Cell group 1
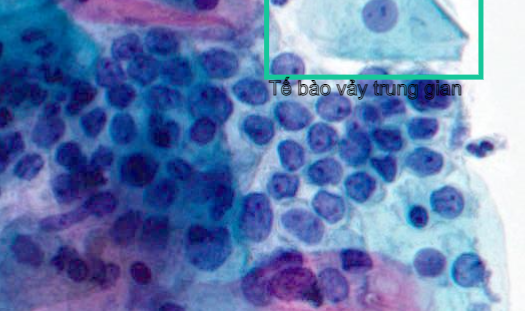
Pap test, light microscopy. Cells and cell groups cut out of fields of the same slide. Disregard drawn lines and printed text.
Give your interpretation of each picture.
The finding here is endocervical cell(s).
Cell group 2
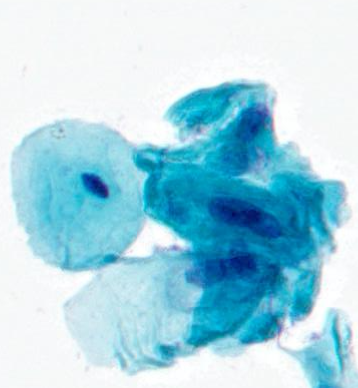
Interpretation: intermediate squamous cell(s).
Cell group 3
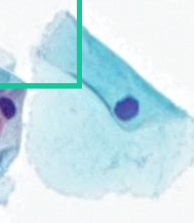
Interpretation: intermediate squamous cell(s).